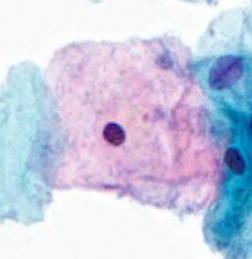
Pap test, light microscopy.
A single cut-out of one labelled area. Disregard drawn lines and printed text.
Finding: superficial squamous cell(s)
Category: normal cellular component